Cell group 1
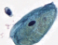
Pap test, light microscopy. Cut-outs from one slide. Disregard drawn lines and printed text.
Read as intermediate squamous cell(s).
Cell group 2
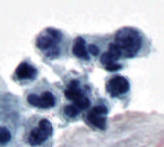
This shows polymorphonuclear neutrophil(s).
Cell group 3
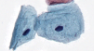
Read as intermediate squamous cell(s).
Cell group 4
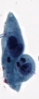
Seen here: ASC-US (category: epithelial cell abnormality, squamous).
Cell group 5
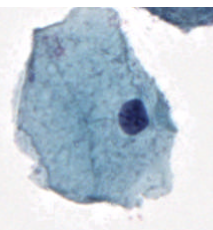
Intermediate squamous cell(s).
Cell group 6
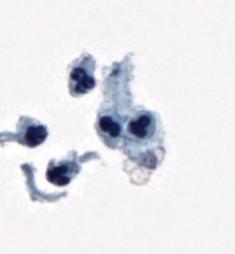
This shows polymorphonuclear neutrophil(s).